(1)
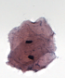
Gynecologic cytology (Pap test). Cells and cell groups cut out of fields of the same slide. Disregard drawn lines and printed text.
Superficial squamous cell(s). Category: normal cellular component.
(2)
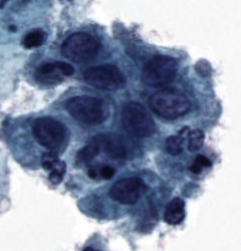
The finding here is atypical squamous cells, cannot exclude HSIL (ASC-H).
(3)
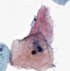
Read as superficial squamous cell(s).
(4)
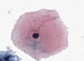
Seen here: superficial squamous cell(s) (category: normal cellular component).
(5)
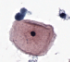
Superficial squamous cell(s).
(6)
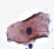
Read as superficial squamous cell(s).
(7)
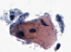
Superficial squamous cell(s). Category: normal cellular component.
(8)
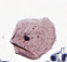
Interpretation: superficial squamous cell(s).